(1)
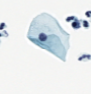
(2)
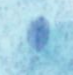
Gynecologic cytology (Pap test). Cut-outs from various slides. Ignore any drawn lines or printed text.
Image 1: intermediate squamous cell(s)
Image 2: Trichomonas vaginalis